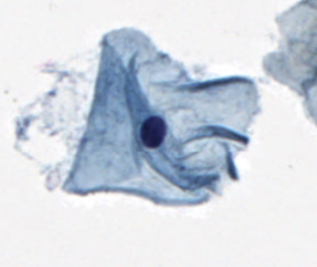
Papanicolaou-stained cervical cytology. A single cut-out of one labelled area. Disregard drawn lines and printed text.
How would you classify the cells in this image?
Superficial squamous cell(s).